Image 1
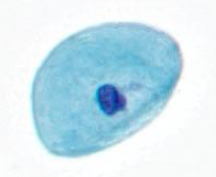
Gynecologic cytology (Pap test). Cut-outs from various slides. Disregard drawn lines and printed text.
Finding: intermediate squamous cell(s)
Category: normal cellular component
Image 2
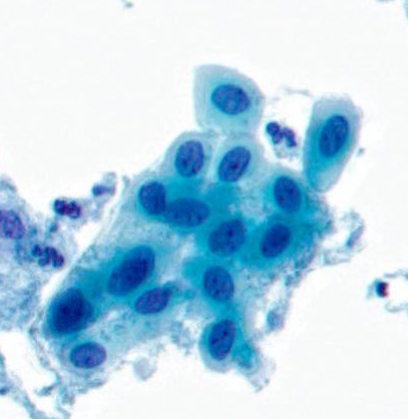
Finding: parabasal cell(s)
Category: normal cellular component
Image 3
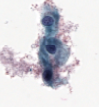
Finding: ASC-US
Category: epithelial cell abnormality, squamous